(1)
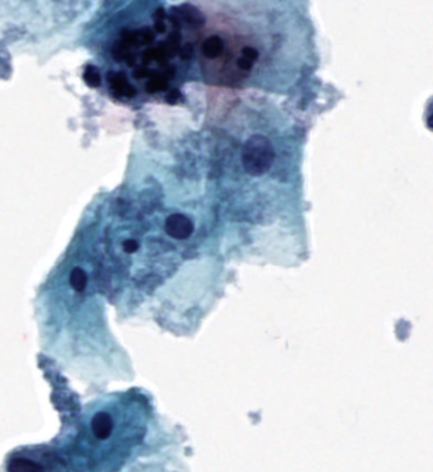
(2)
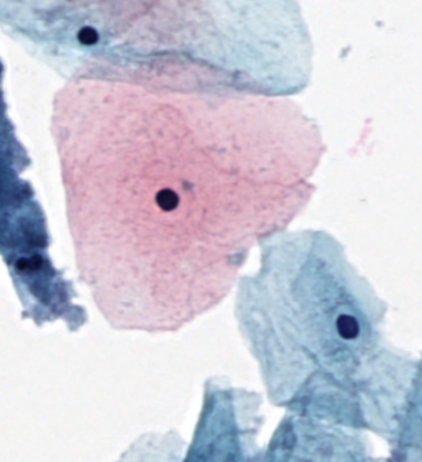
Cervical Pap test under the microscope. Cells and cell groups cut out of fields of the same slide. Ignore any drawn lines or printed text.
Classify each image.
Image 1: shift in flora suggestive of bacterial vaginosis
Image 2: superficial squamous cell(s)